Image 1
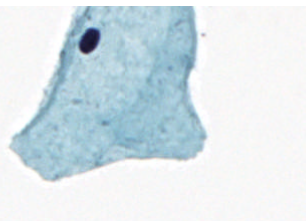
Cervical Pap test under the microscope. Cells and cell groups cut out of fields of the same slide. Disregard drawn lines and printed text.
Superficial squamous cell(s). Category: normal cellular component.
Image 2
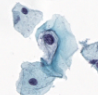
Seen here: low-grade squamous intraepithelial lesion (LSIL) (category: epithelial cell abnormality, squamous).